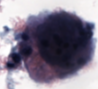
Pap test, light microscopy.
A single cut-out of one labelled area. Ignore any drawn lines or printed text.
Gardnerella vaginalis (shift in flora suggestive of bacterial vaginosis).